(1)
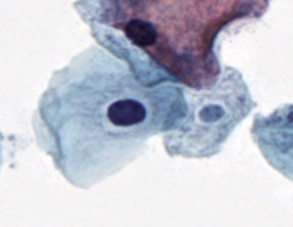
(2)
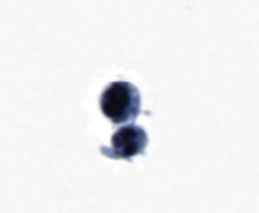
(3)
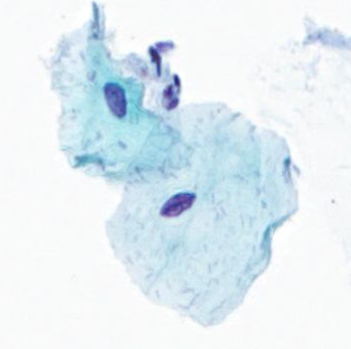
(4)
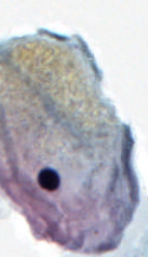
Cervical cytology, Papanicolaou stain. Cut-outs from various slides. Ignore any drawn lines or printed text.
Image 1: intermediate squamous cell(s)
Image 2: polymorphonuclear neutrophil(s)
Image 3: intermediate squamous cell(s)
Image 4: superficial squamous cell(s)